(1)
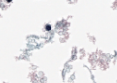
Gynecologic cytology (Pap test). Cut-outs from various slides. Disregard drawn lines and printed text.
Seen here: Candida spp. (category: organism).
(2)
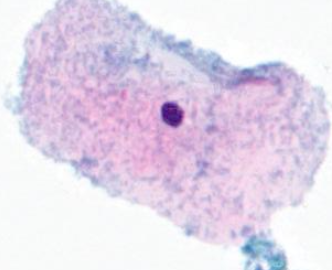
Interpretation: Gardnerella vaginalis.